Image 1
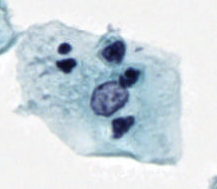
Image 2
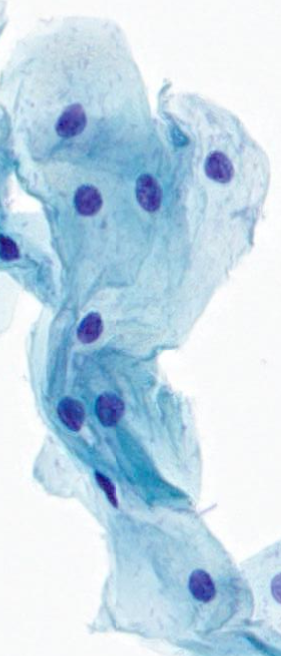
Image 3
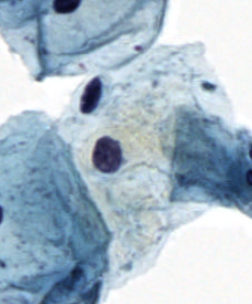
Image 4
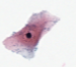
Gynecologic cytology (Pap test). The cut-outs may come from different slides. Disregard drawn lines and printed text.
Image 1: intermediate squamous cell(s)
Image 2: ASC-US
Image 3: intermediate squamous cell(s)
Image 4: superficial squamous cell(s)